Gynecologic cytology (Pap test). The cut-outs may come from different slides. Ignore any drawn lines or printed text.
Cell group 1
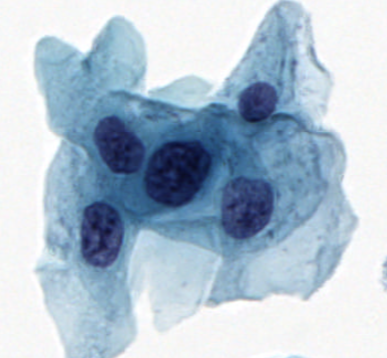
The finding here is low-grade squamous intraepithelial lesion (LSIL).
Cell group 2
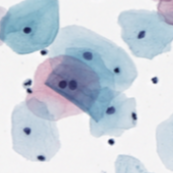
The finding here is intermediate squamous cell(s).
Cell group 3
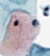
Superficial squamous cell(s).
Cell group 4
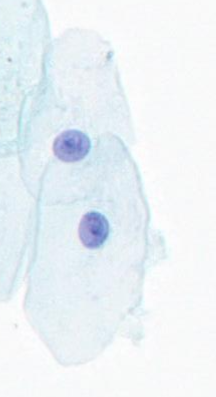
Interpretation: intermediate squamous cell(s).
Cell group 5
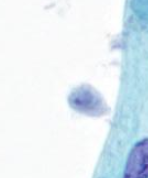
Trichomonas vaginalis. Category: organism.